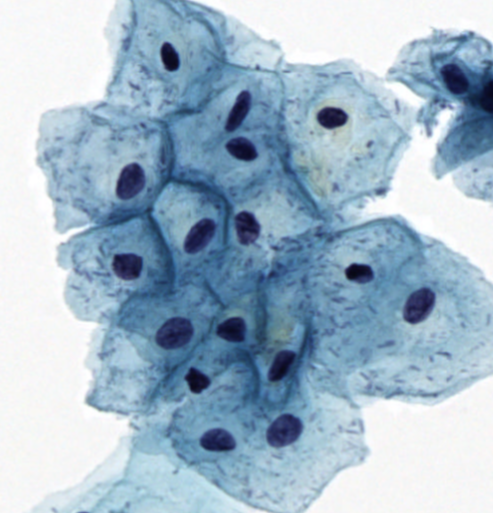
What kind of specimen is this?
Pap test, light microscopy.
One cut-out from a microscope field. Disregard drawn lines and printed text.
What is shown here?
Intermediate squamous cell(s). Category: normal cellular component.